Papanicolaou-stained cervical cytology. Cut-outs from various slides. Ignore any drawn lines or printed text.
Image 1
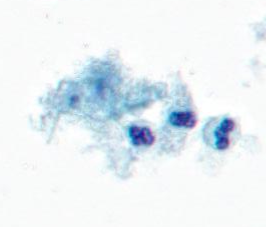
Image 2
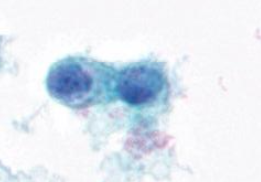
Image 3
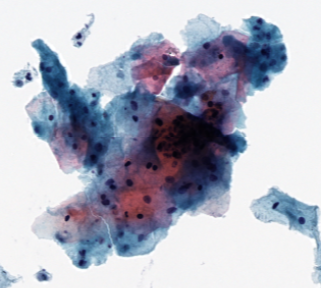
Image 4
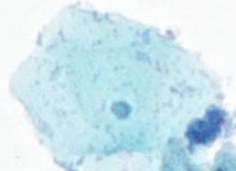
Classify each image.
Image 1: Trichomonas vaginalis
Image 2: atypical endocervical cells, NOS
Image 3: Gardnerella vaginalis (shift in flora suggestive of bacterial vaginosis)
Image 4: Gardnerella vaginalis (shift in flora suggestive of bacterial vaginosis)